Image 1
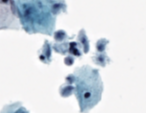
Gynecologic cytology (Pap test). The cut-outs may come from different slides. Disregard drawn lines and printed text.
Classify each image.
Interpretation: Trichomonas vaginalis.
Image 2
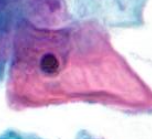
This shows superficial squamous cell(s).
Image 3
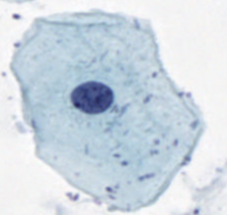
Interpretation: intermediate squamous cell(s).
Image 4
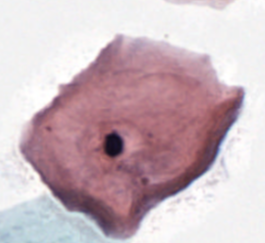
This shows superficial squamous cell(s).
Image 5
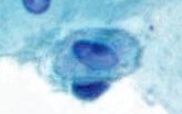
This shows squamous metaplasia.
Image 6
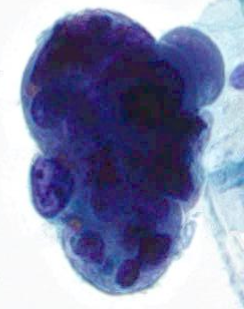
High-grade squamous intraepithelial lesion (HSIL).
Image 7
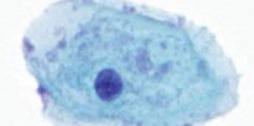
Read as Gardnerella vaginalis (shift in flora suggestive of bacterial vaginosis).
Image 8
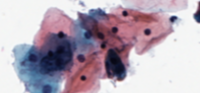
Superficial squamous cell(s).